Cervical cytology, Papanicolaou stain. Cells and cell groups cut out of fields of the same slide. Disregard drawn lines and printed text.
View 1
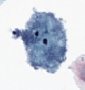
Seen here: shift in flora suggestive of bacterial vaginosis (category: organism).
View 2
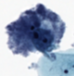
Interpretation: shift in flora suggestive of bacterial vaginosis.
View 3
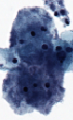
Interpretation: shift in flora suggestive of bacterial vaginosis.
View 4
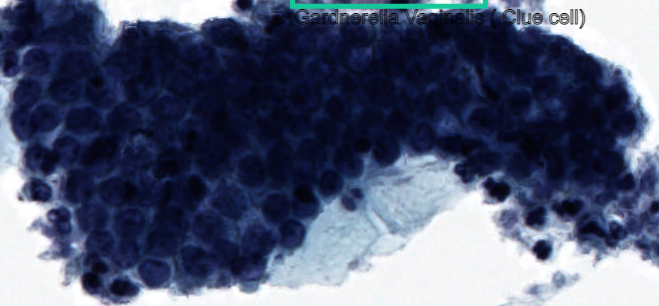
This shows endocervical cell(s).
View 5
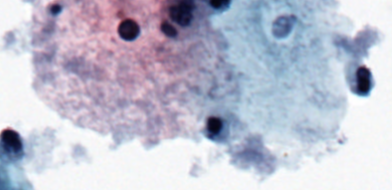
Interpretation: shift in flora suggestive of bacterial vaginosis.